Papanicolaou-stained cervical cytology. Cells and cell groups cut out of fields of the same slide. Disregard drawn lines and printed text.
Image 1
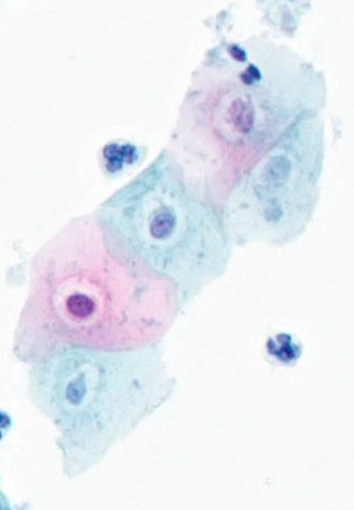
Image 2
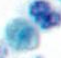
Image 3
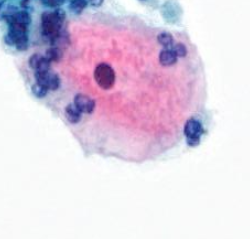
Image 1: squamous cell(s) with a perinuclear halo
Image 2: Trichomonas vaginalis
Image 3: superficial squamous cell(s)